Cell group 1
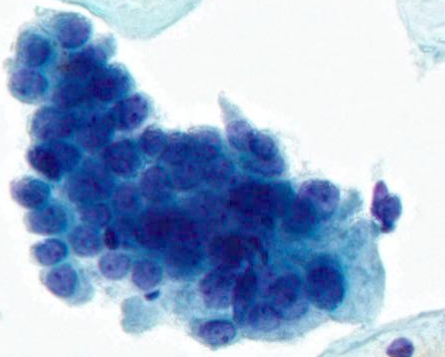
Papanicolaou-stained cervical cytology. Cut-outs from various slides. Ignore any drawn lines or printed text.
Interpretation: atypical endocervical cells, favor neoplastic.
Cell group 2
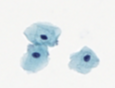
The finding here is intermediate squamous cell(s).